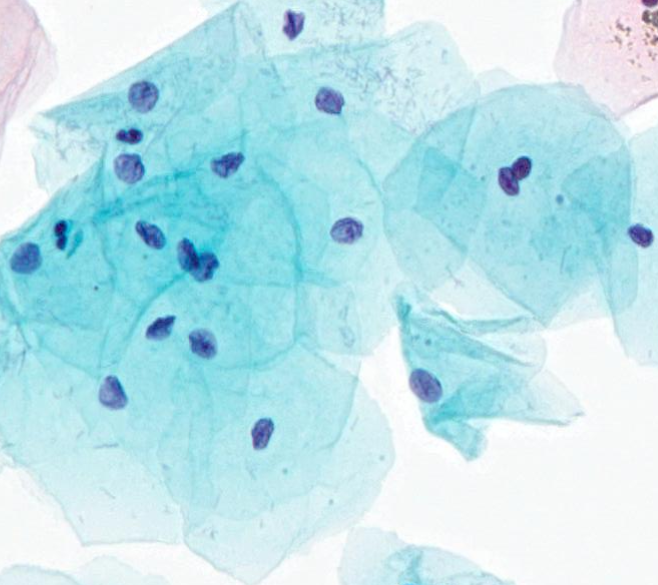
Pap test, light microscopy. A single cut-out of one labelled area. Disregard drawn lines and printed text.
This shows intermediate squamous cell(s).